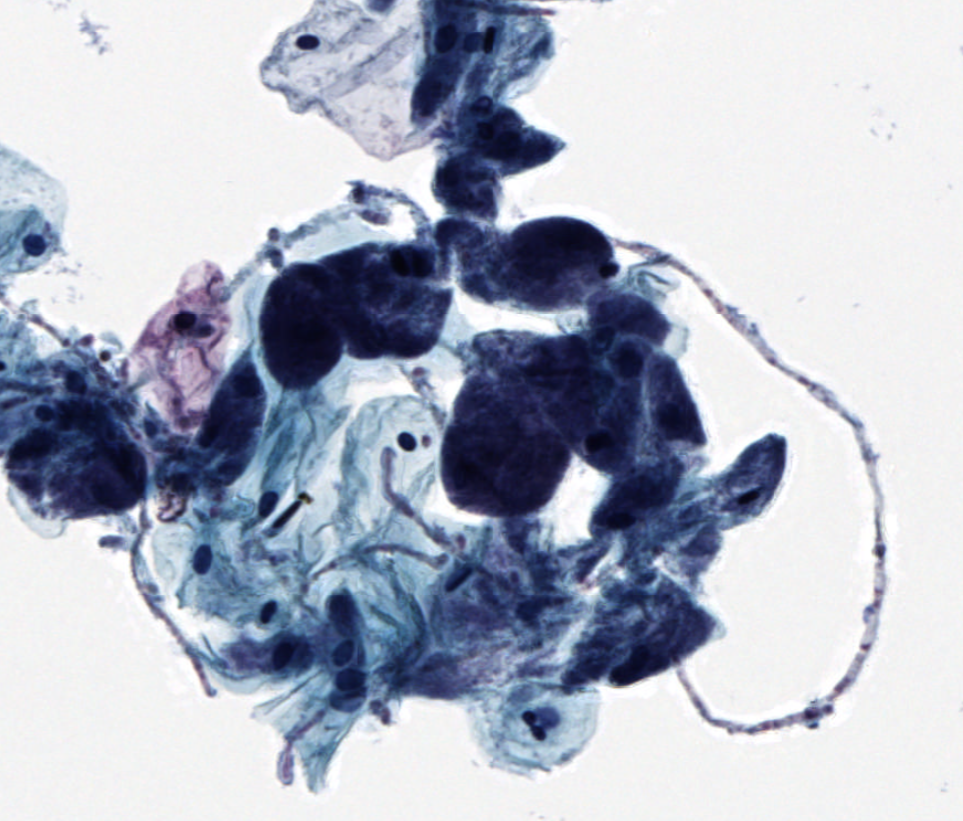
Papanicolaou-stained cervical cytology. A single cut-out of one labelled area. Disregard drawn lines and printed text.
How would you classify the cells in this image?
Fungal organisms morphologically consistent with Candida spp. Category: organism.